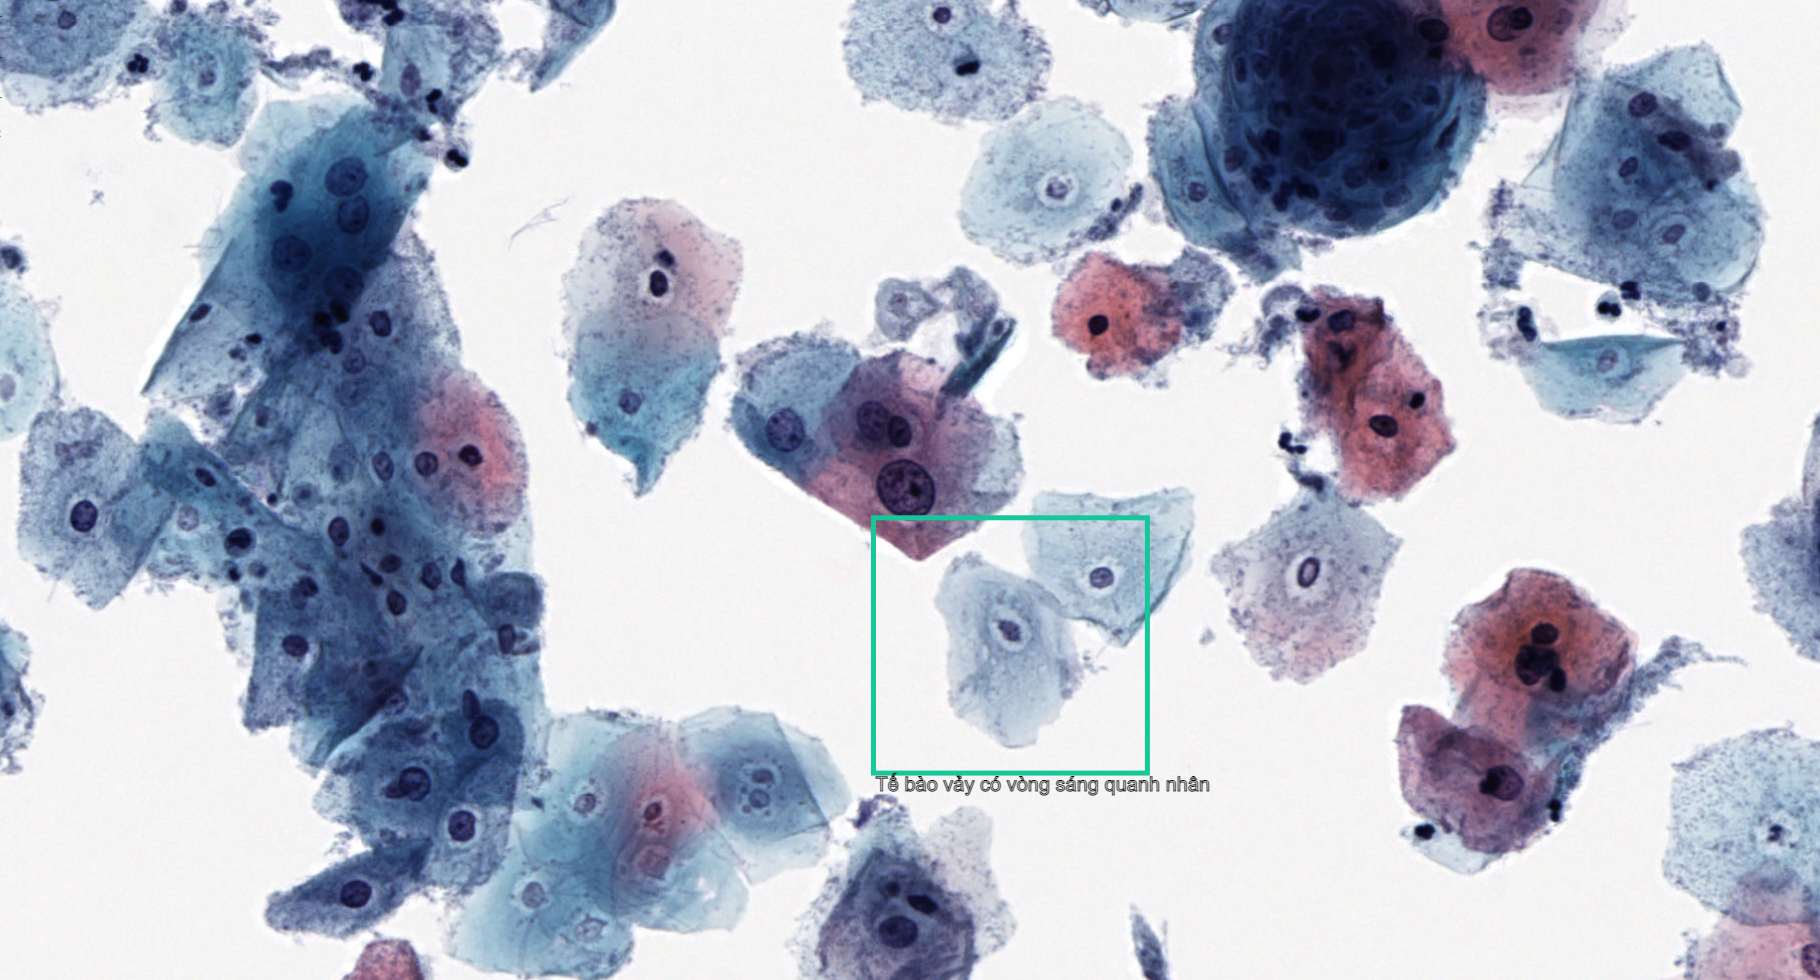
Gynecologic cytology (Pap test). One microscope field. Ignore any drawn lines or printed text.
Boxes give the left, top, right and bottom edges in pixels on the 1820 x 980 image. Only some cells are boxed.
Squamous cell(s) with a perinuclear halo at left=873, top=518, right=1147, bottom=773
Squamous cell(s) with a perinuclear halo at left=910, top=73, right=1195, bottom=302
Squamous cell(s) with a perinuclear halo at left=1160, top=452, right=1486, bottom=706